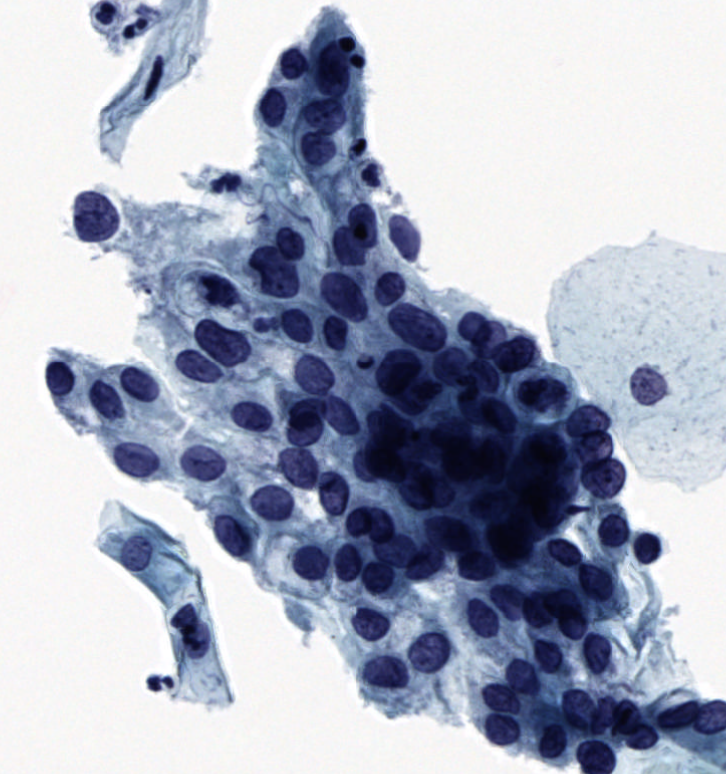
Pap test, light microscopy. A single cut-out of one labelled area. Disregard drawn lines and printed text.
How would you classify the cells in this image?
Seen here: ASC-H (category: epithelial cell abnormality, squamous).